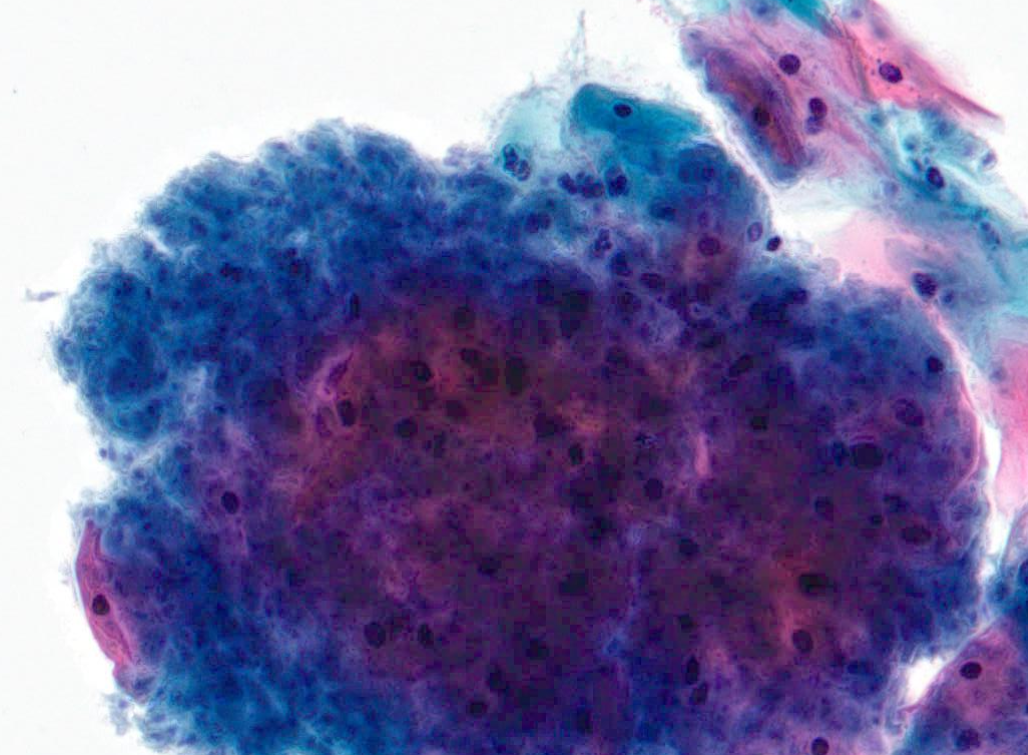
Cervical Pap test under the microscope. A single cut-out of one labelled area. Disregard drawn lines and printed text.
Trichomonas vaginalis.